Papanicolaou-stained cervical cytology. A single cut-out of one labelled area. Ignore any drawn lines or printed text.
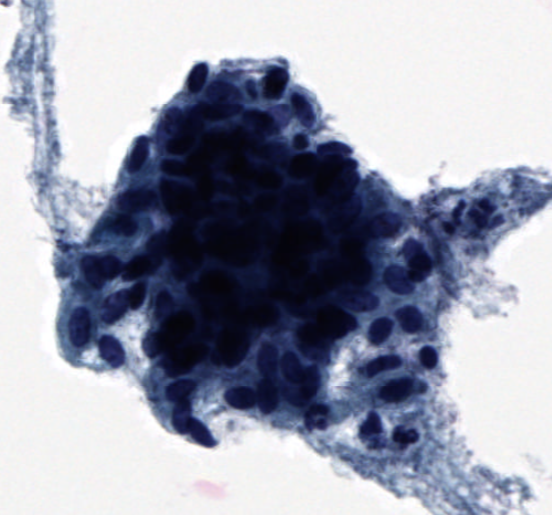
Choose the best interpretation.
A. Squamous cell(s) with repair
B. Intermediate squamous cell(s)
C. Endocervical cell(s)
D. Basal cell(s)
C. Endocervical cell(s)